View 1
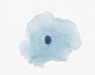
Cervical Pap test under the microscope.
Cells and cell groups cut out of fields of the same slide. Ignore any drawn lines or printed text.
Read as superficial squamous cell(s).
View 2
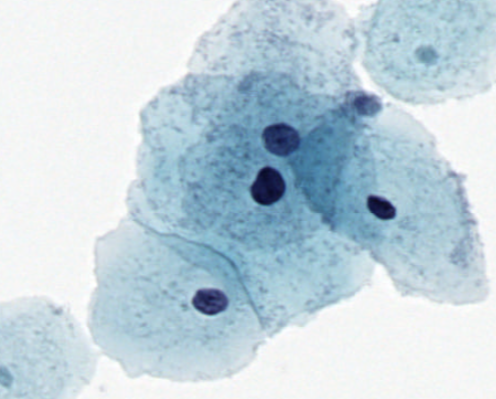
Interpretation: intermediate squamous cell(s).
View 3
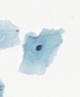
Read as superficial squamous cell(s).